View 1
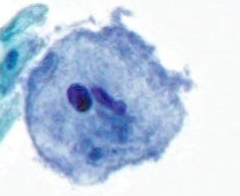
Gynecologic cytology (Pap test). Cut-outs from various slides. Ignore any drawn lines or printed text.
Finding: Gardnerella vaginalis
Category: organism
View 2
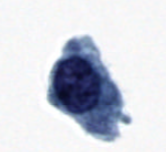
Finding: atypical squamous cells, cannot exclude HSIL (ASC-H)
Category: epithelial cell abnormality, squamous
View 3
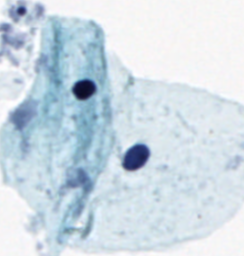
Finding: superficial squamous cell(s)
Category: normal cellular component